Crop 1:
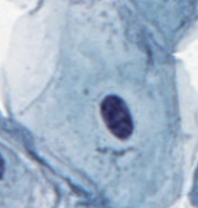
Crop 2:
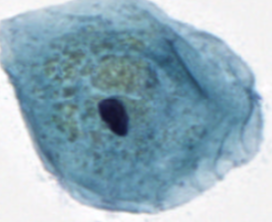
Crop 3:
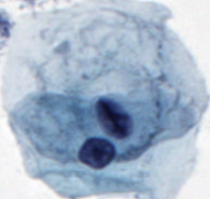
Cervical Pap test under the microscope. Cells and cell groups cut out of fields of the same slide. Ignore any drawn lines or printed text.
Crop 1: intermediate squamous cell(s)
Crop 2: superficial squamous cell(s)
Crop 3: intermediate squamous cell(s)